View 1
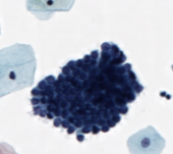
Pap test, light microscopy.
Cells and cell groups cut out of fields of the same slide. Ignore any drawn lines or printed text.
Finding: endocervical cell(s)
Category: normal cellular component
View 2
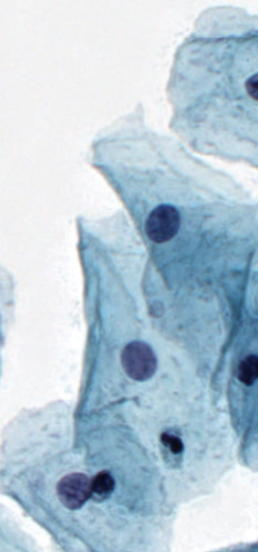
Finding: intermediate squamous cell(s)
Category: normal cellular component
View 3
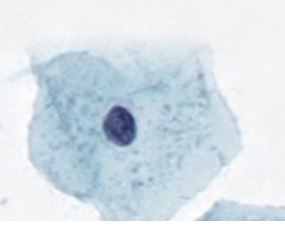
Finding: intermediate squamous cell(s)
Category: normal cellular component
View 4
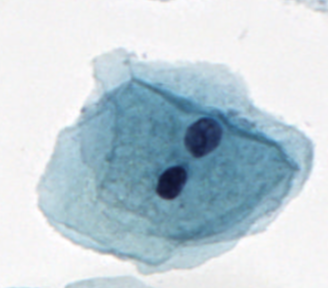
Finding: intermediate squamous cell(s)
Category: normal cellular component
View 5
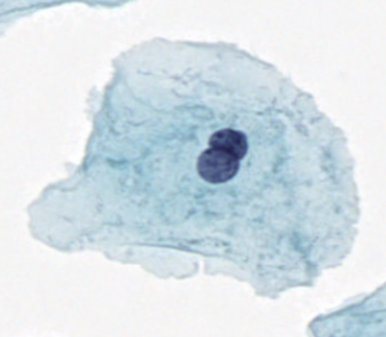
Finding: intermediate squamous cell(s)
Category: normal cellular component